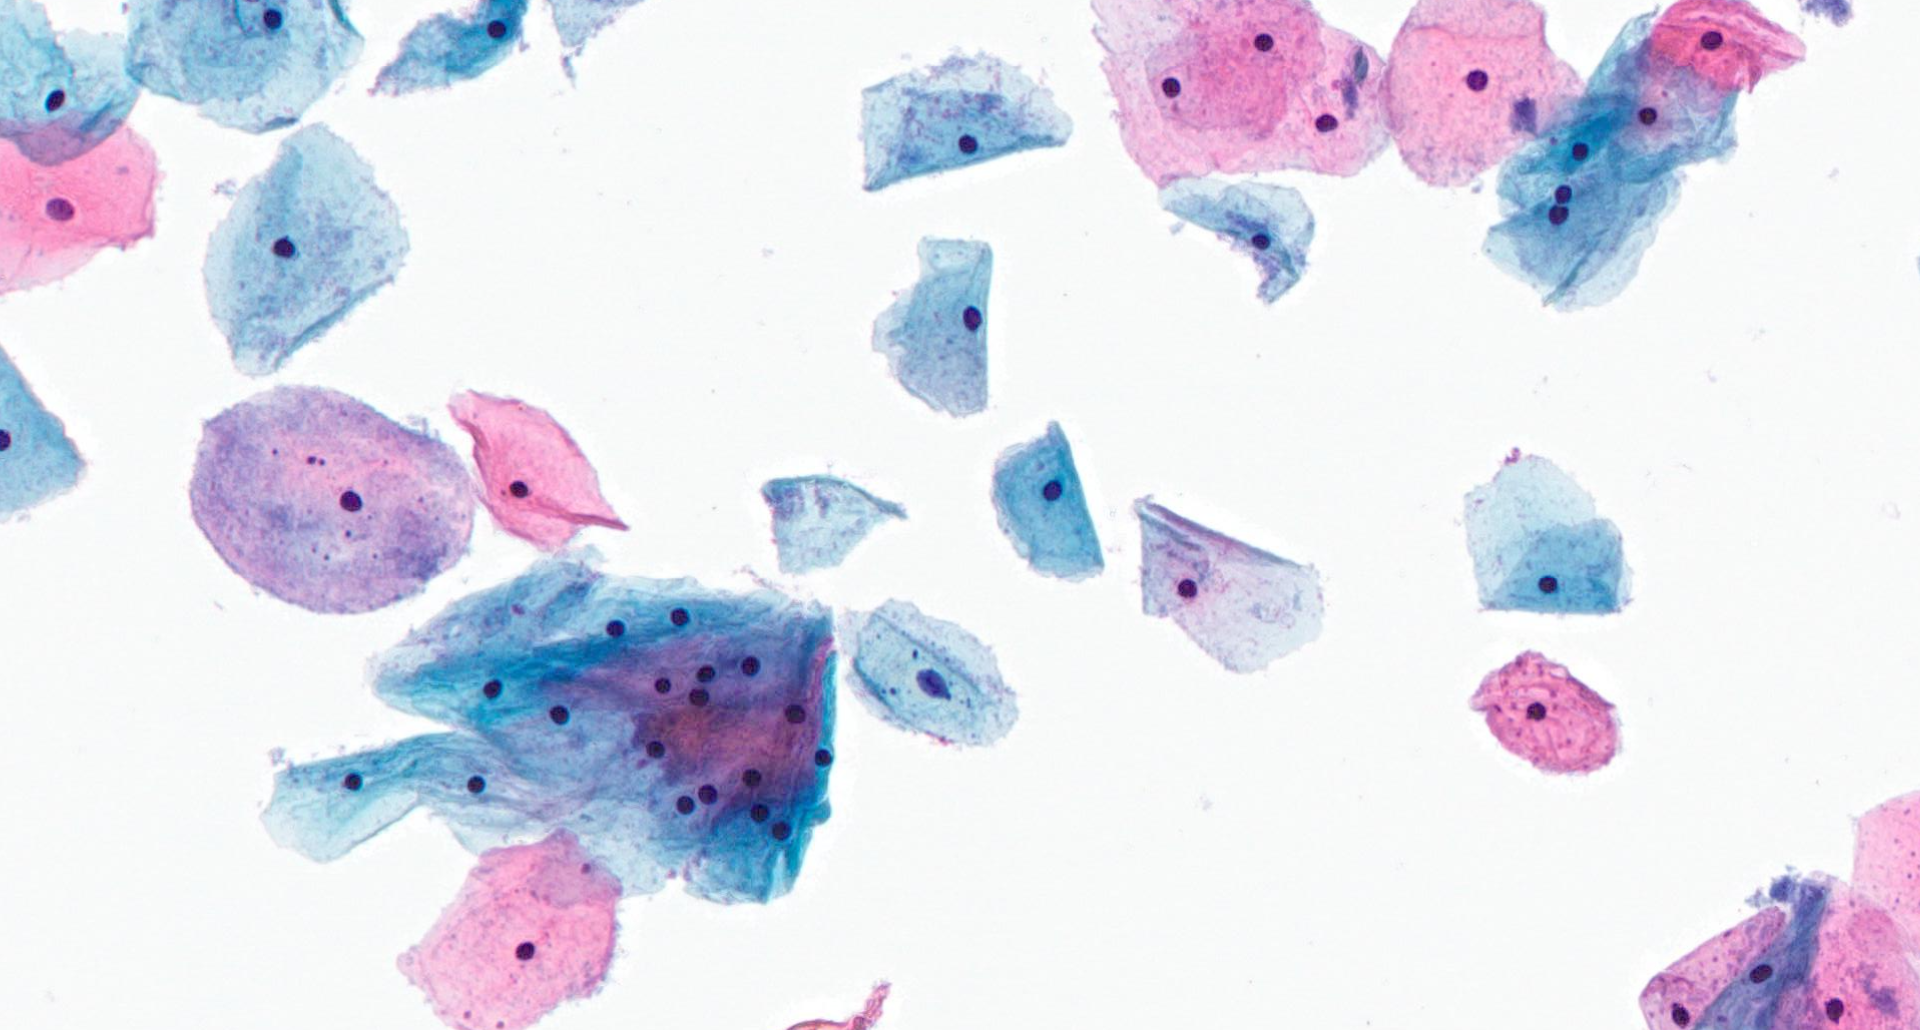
Papanicolaou-stained cervical cytology.
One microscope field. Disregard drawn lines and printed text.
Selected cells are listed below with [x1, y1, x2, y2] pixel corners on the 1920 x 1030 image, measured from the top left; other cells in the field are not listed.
1. Gardnerella vaginalis: [159, 361, 518, 642]
2. Gardnerella vaginalis: [190, 103, 450, 392]
3. Superficial squamous cell(s): [828, 564, 1055, 775]
4. Superficial squamous cell(s): [837, 219, 1045, 452]
5. Superficial squamous cell(s): [1460, 635, 1658, 812]